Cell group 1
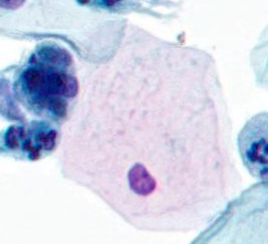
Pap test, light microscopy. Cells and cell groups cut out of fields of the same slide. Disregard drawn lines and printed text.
Finding: superficial squamous cell(s)
Category: normal cellular component
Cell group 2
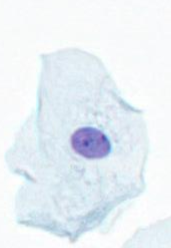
Finding: intermediate squamous cell(s)
Category: normal cellular component
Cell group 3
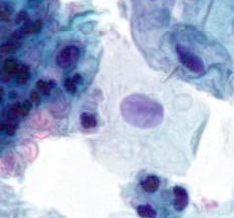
Finding: intermediate squamous cell(s)
Category: normal cellular component
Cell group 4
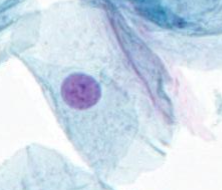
Finding: intermediate squamous cell(s)
Category: normal cellular component
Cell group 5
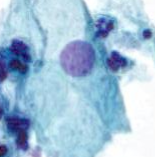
Finding: intermediate squamous cell(s)
Category: normal cellular component